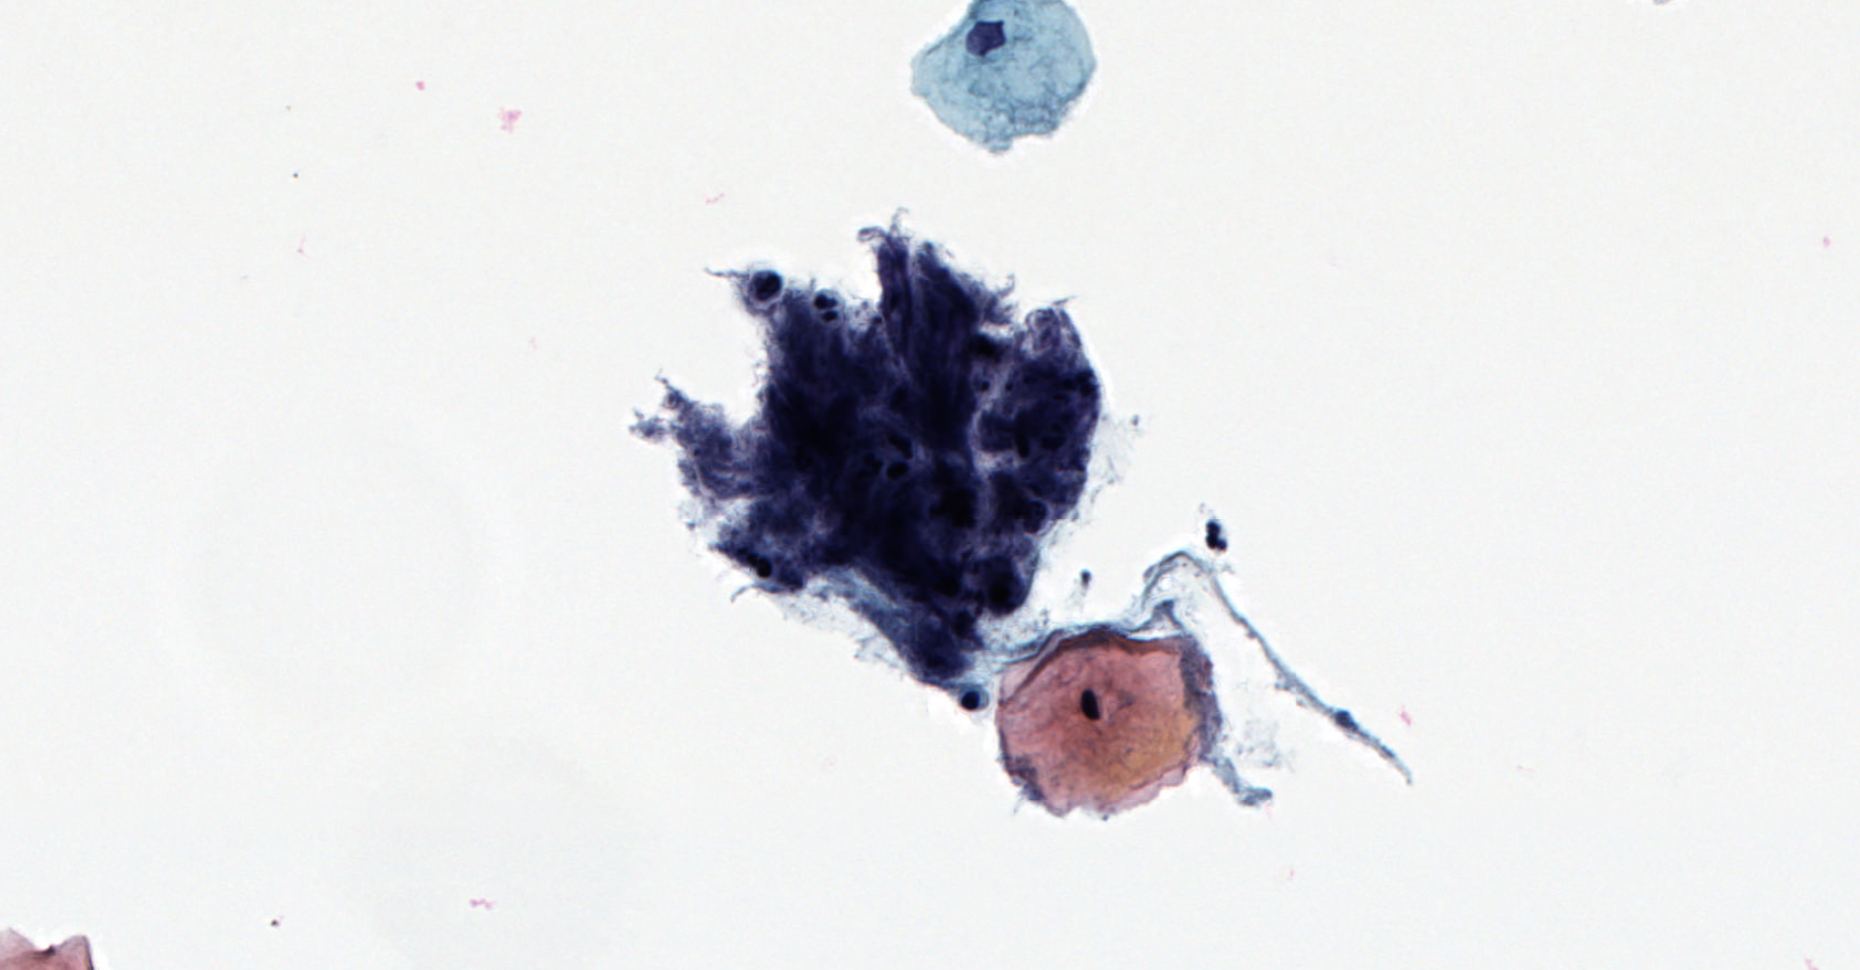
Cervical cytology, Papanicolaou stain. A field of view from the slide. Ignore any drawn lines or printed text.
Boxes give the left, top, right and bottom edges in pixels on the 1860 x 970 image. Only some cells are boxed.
- left=500, top=213, right=1149, bottom=687: Actinomyces spp.
- left=975, top=598, right=1261, bottom=853: superficial squamous cell(s)